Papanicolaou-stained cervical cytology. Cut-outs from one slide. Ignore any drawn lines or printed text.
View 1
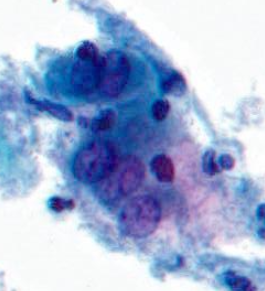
Seen here: endocervical cells with repair (category: non-neoplastic finding).
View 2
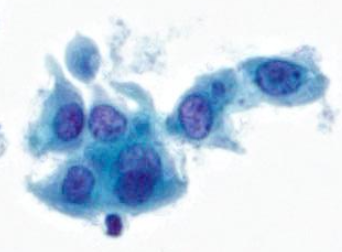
Squamous metaplasia.
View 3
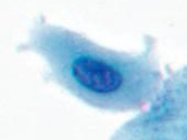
Interpretation: squamous metaplasia.
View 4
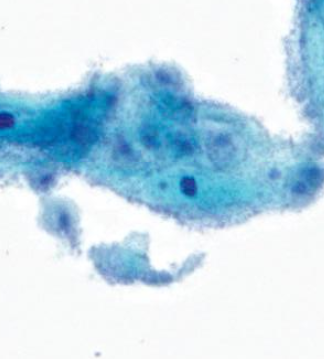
Read as Trichomonas vaginalis.
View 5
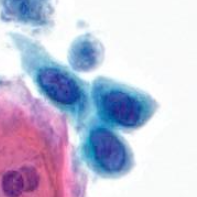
Interpretation: squamous metaplasia.